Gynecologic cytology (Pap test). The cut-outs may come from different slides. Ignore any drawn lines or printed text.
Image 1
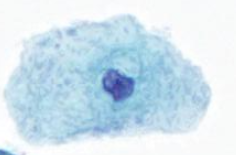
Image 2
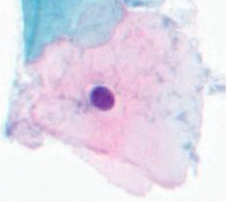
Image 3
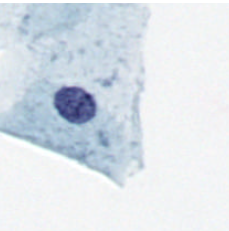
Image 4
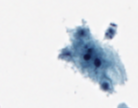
{"image_1": "Gardnerella vaginalis", "image_2": "superficial squamous cell(s)", "image_3": "intermediate squamous cell(s)", "image_4": "Trichomonas vaginalis"}